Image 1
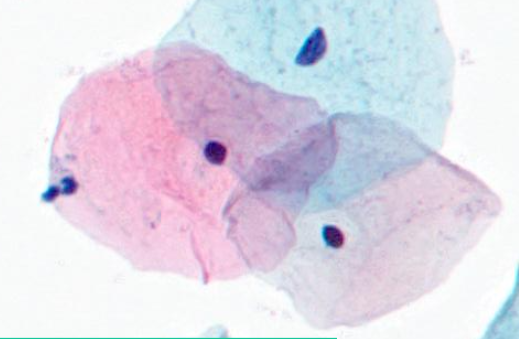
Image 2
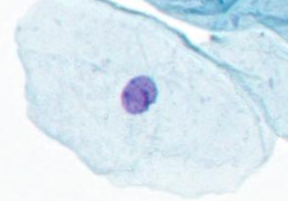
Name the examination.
Gynecologic cytology (Pap test).
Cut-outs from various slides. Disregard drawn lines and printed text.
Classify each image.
Image 1: superficial squamous cell(s)
Image 2: intermediate squamous cell(s)